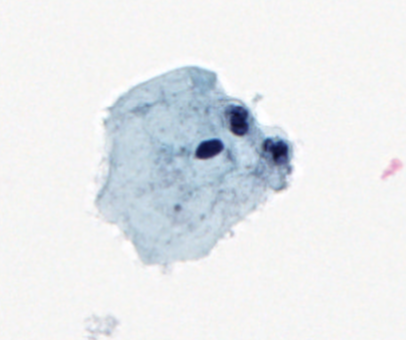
Papanicolaou-stained cervical cytology.
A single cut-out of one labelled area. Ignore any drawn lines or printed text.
Interpretation: superficial squamous cell(s).